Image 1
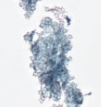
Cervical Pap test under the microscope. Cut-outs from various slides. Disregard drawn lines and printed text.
Finding: fungal organisms morphologically consistent with Candida spp.
Category: organism
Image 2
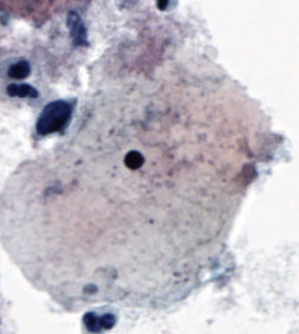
Finding: superficial squamous cell(s)
Category: normal cellular component
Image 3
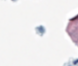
Finding: Trichomonas vaginalis
Category: organism
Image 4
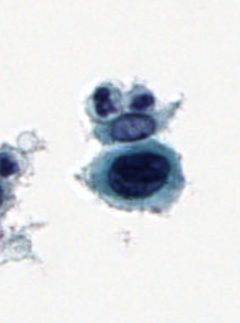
Finding: high-grade squamous intraepithelial lesion (HSIL)
Category: epithelial cell abnormality, squamous